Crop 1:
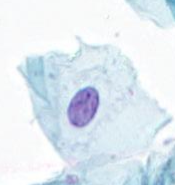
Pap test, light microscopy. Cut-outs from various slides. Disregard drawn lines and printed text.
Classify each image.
Seen here: intermediate squamous cell(s) (category: normal cellular component).
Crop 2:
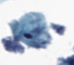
Interpretation: Gardnerella vaginalis (shift in flora suggestive of bacterial vaginosis).
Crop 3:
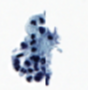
Polymorphonuclear neutrophil(s).
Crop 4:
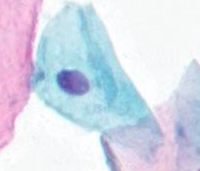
The finding here is intermediate squamous cell(s).
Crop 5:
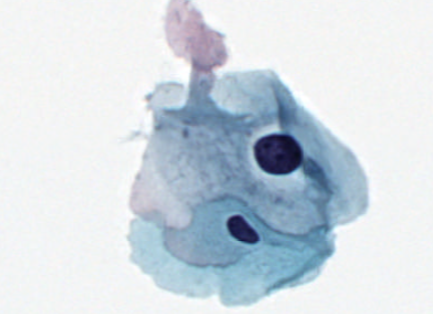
This shows intermediate squamous cell(s).